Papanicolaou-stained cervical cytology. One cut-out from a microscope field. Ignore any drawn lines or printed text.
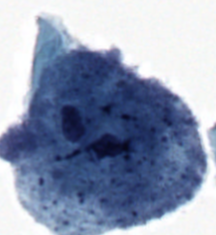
Gardnerella vaginalis (shift in flora suggestive of bacterial vaginosis).